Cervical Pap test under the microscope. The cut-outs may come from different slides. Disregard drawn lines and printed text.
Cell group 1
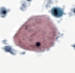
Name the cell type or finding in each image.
Interpretation: superficial squamous cell(s).
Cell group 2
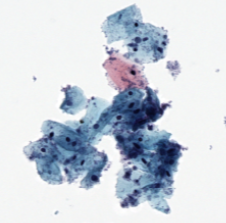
Gardnerella vaginalis.
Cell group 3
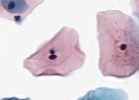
This shows superficial squamous cell(s).